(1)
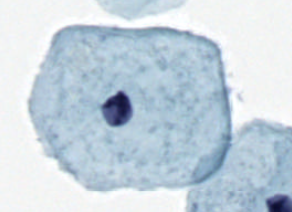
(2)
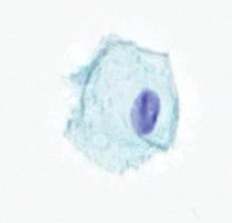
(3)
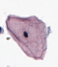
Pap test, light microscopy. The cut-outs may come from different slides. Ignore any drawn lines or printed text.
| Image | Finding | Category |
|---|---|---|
| 1 | intermediate squamous cell(s) | normal cellular component |
| 2 | atypical squamous cells of undetermined significance (ASC-US) | epithelial cell abnormality, squamous |
| 3 | superficial squamous cell(s) | normal cellular component |